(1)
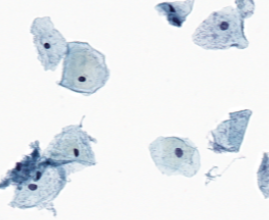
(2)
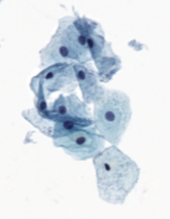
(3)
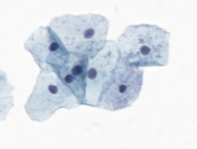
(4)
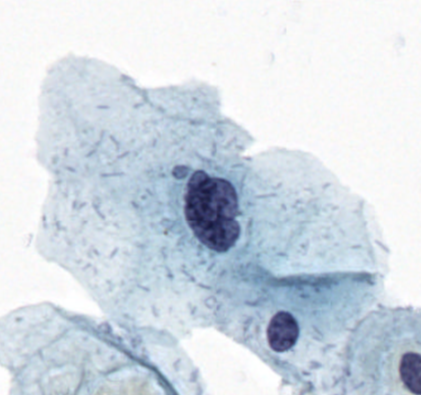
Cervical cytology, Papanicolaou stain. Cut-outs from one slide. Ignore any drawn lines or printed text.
Image 1: intermediate squamous cell(s)
Image 2: intermediate squamous cell(s)
Image 3: intermediate squamous cell(s)
Image 4: atypical squamous cells of undetermined significance (ASC-US)